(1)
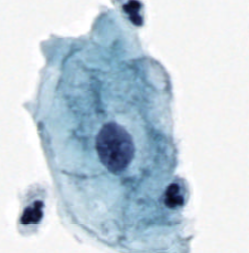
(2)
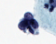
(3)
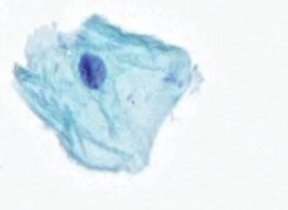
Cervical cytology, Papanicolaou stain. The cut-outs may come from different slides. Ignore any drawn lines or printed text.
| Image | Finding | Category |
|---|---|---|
| 1 | intermediate squamous cell(s) | normal cellular component |
| 2 | high-grade squamous intraepithelial lesion (HSIL) | epithelial cell abnormality, squamous |
| 3 | intermediate squamous cell(s) | normal cellular component |